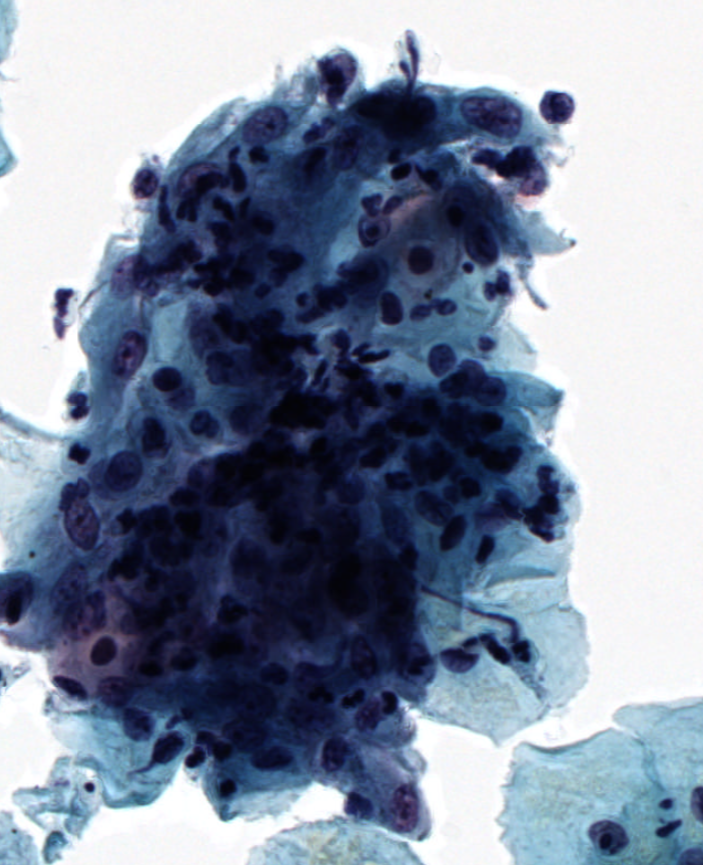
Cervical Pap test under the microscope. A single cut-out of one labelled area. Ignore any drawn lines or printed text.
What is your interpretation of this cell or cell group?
Seen here: high-grade squamous intraepithelial lesion (HSIL) (category: epithelial cell abnormality, squamous).